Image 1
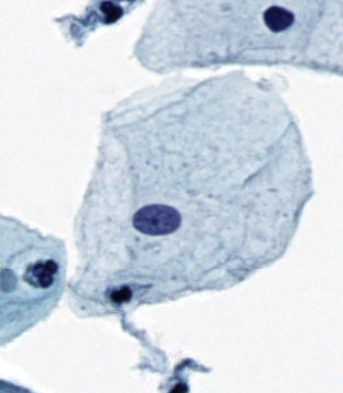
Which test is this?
Gynecologic cytology (Pap test).
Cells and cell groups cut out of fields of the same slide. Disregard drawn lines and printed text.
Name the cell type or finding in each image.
Seen here: intermediate squamous cell(s) (category: normal cellular component).
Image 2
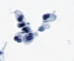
Neutrophil(s).
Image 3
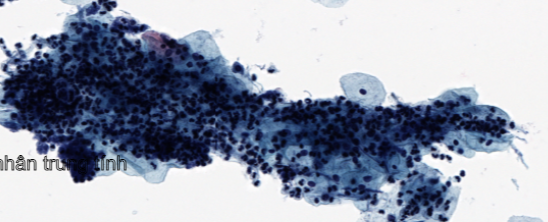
The finding here is neutrophil(s).
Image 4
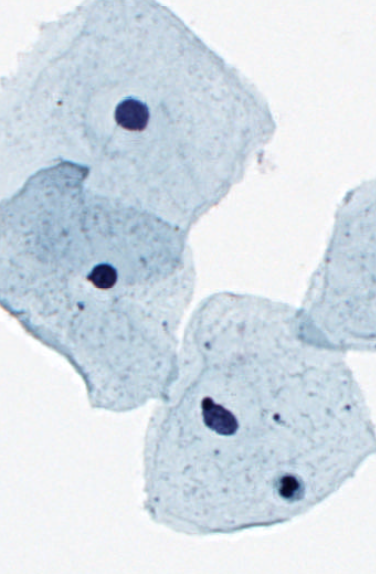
Intermediate squamous cell(s).
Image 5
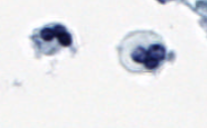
This shows neutrophil(s).
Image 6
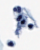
Neutrophil(s).